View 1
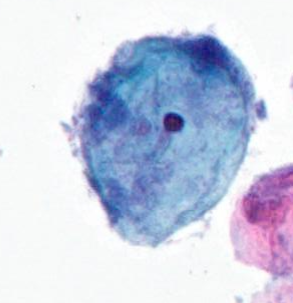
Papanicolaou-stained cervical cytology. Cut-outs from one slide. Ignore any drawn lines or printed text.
Shift in flora suggestive of bacterial vaginosis. Category: organism.
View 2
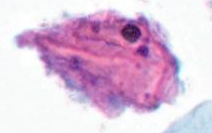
Shift in flora suggestive of bacterial vaginosis. Category: organism.
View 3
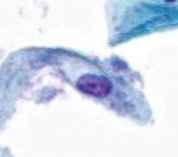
Seen here: squamous metaplasia (category: non-neoplastic finding).
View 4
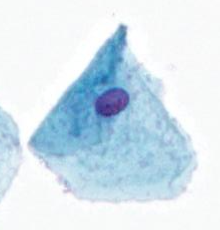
Intermediate squamous cell(s). Category: normal cellular component.
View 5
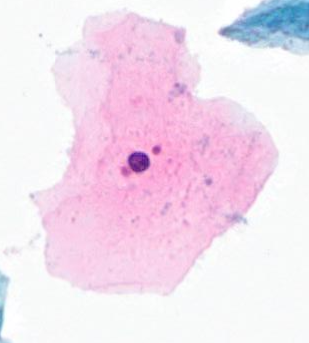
Superficial squamous cell(s). Category: normal cellular component.
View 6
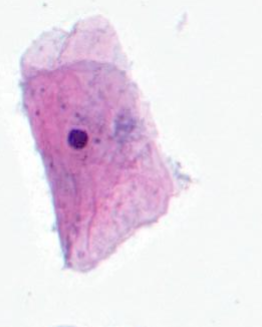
Seen here: superficial squamous cell(s) (category: normal cellular component).